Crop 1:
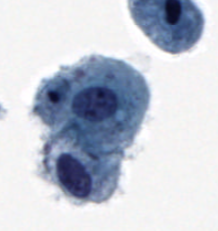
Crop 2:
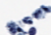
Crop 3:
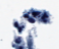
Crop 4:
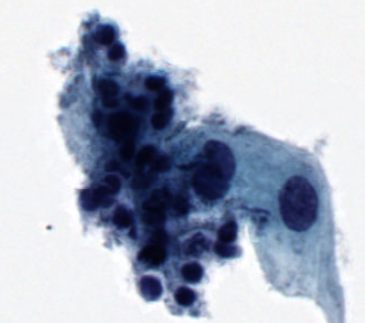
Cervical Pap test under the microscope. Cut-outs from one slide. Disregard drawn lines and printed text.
Crop 1: squamous metaplasia
Crop 2: neutrophil(s)
Crop 3: neutrophil(s)
Crop 4: ASC-US